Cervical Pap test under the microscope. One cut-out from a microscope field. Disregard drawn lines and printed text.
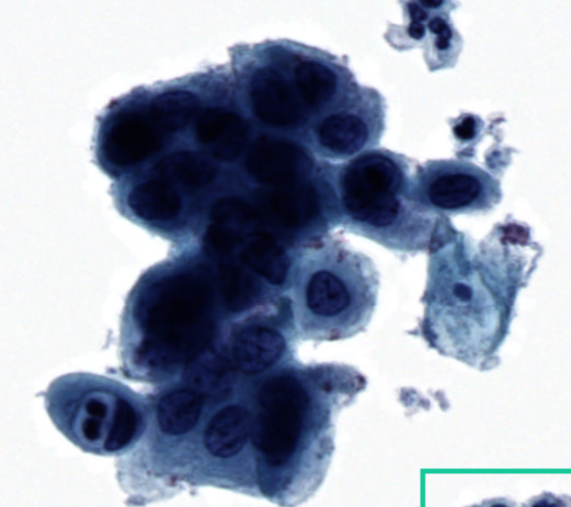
Endometrial cells.